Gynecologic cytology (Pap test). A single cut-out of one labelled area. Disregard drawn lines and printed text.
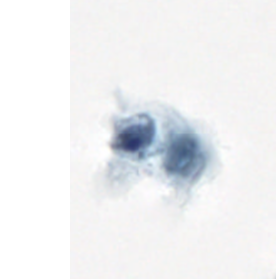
{"finding": "Trichomonas vaginalis", "category": "organism"}